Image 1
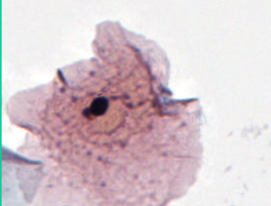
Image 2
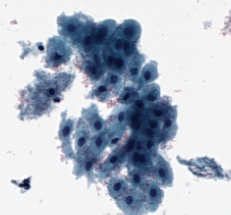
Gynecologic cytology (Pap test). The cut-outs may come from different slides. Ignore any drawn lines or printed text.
Image 1: superficial squamous cell(s)
Image 2: parabasal cell(s)